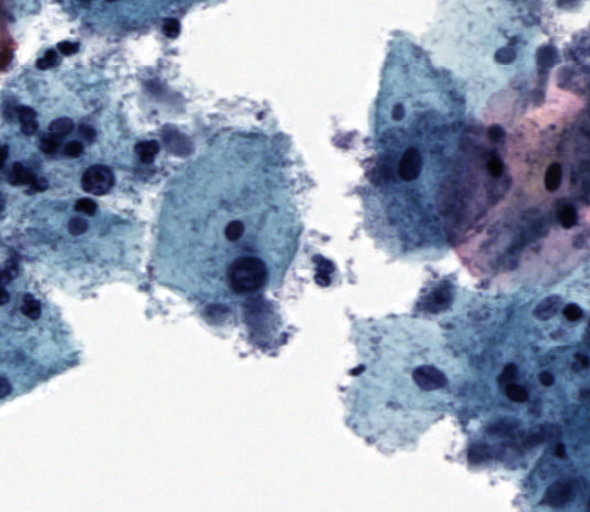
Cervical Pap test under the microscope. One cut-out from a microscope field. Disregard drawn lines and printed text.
Read as shift in flora suggestive of bacterial vaginosis.